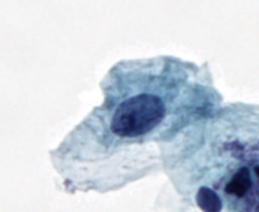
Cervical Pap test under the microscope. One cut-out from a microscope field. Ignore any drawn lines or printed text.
The finding here is parabasal cell(s).